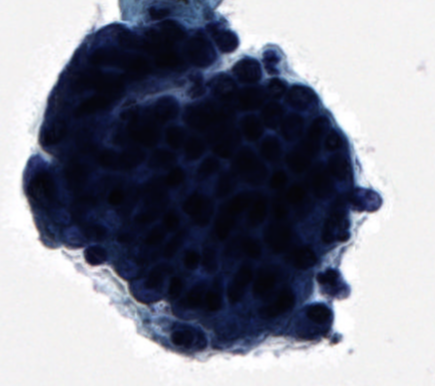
Cervical cytology, Papanicolaou stain.
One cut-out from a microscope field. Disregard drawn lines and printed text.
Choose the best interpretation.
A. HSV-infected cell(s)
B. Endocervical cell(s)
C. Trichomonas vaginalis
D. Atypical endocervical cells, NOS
B. Endocervical cell(s)